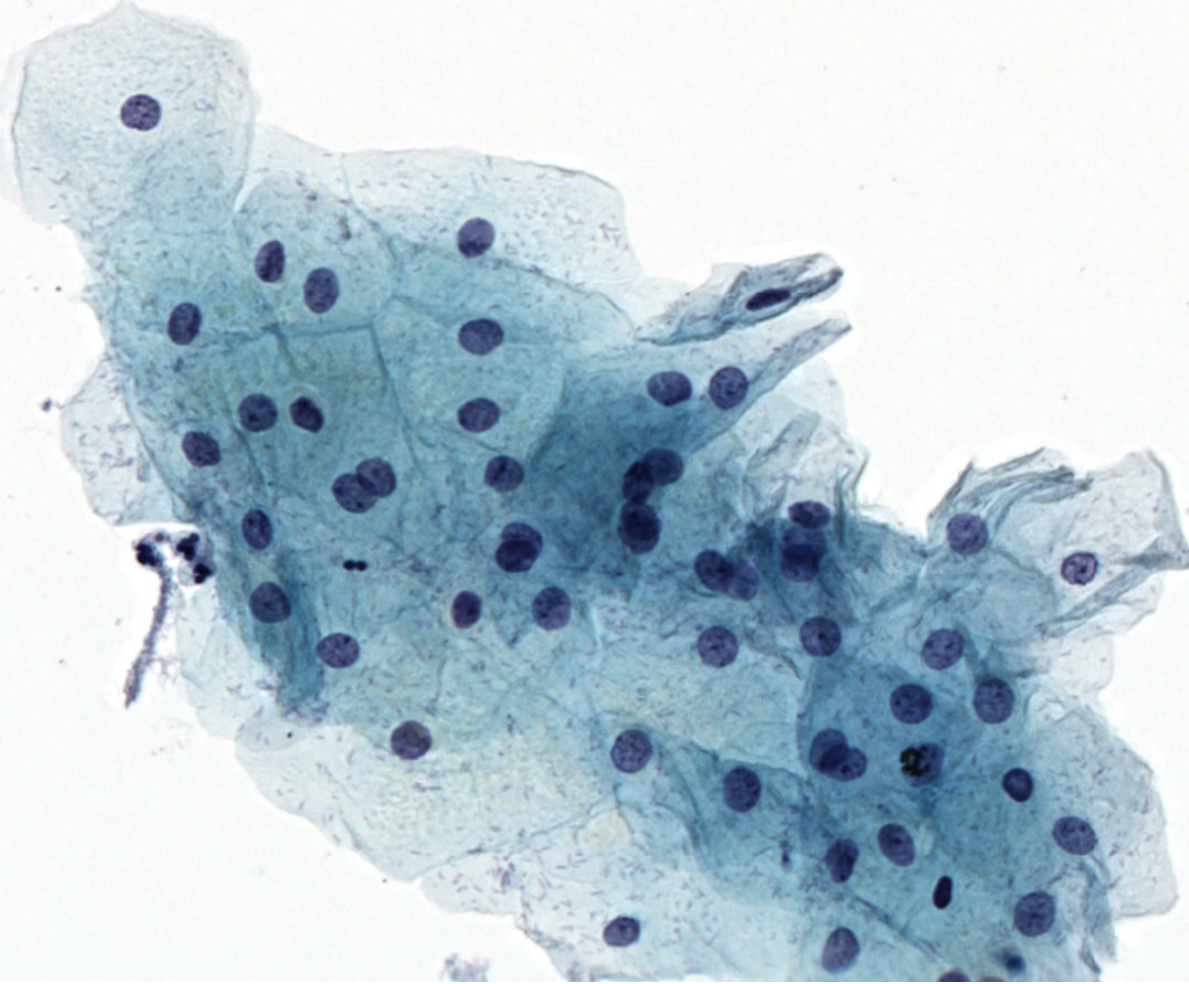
Cervical cytology, Papanicolaou stain.
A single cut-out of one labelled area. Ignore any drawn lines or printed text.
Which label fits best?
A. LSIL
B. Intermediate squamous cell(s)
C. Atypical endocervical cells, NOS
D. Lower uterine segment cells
B. Intermediate squamous cell(s)